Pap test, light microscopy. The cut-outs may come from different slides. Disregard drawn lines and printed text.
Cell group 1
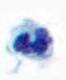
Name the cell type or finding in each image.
Polymorphonuclear neutrophil(s).
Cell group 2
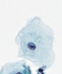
Read as intermediate squamous cell(s).
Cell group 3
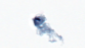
Polymorphonuclear neutrophil(s).
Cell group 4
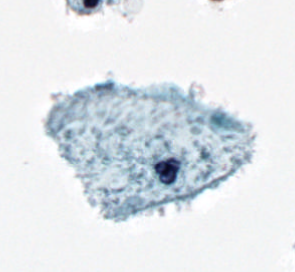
This shows intermediate squamous cell(s).
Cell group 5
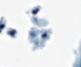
Read as Trichomonas vaginalis.
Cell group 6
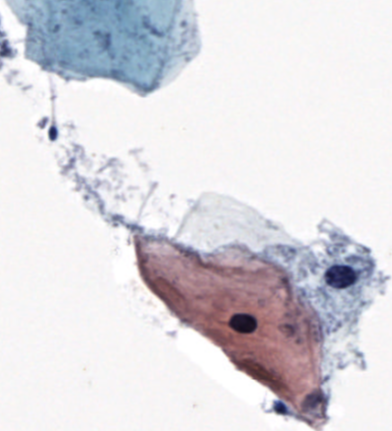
Interpretation: fungal organisms morphologically consistent with Candida spp.
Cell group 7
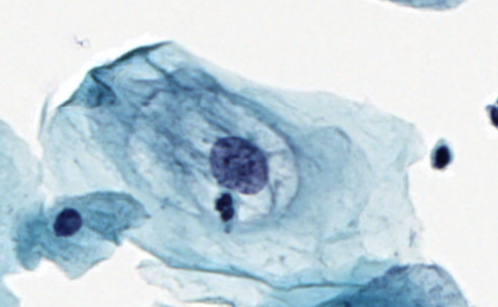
Interpretation: intermediate squamous cell(s).
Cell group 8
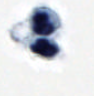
This shows polymorphonuclear neutrophil(s).